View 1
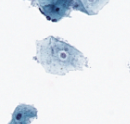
Pap test, light microscopy.
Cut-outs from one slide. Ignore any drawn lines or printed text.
Squamous cell(s) with a perinuclear halo.
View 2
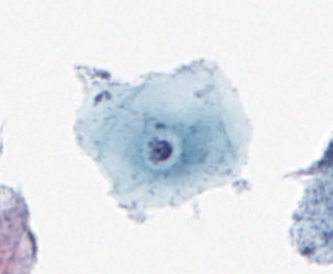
Read as squamous cell(s) with a perinuclear halo.
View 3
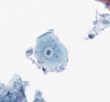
This shows squamous cell(s) with a perinuclear halo.
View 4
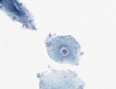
The finding here is squamous cell(s) with a perinuclear halo.